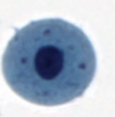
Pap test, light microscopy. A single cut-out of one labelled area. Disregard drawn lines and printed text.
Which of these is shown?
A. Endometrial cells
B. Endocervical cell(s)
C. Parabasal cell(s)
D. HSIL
C. Parabasal cell(s)